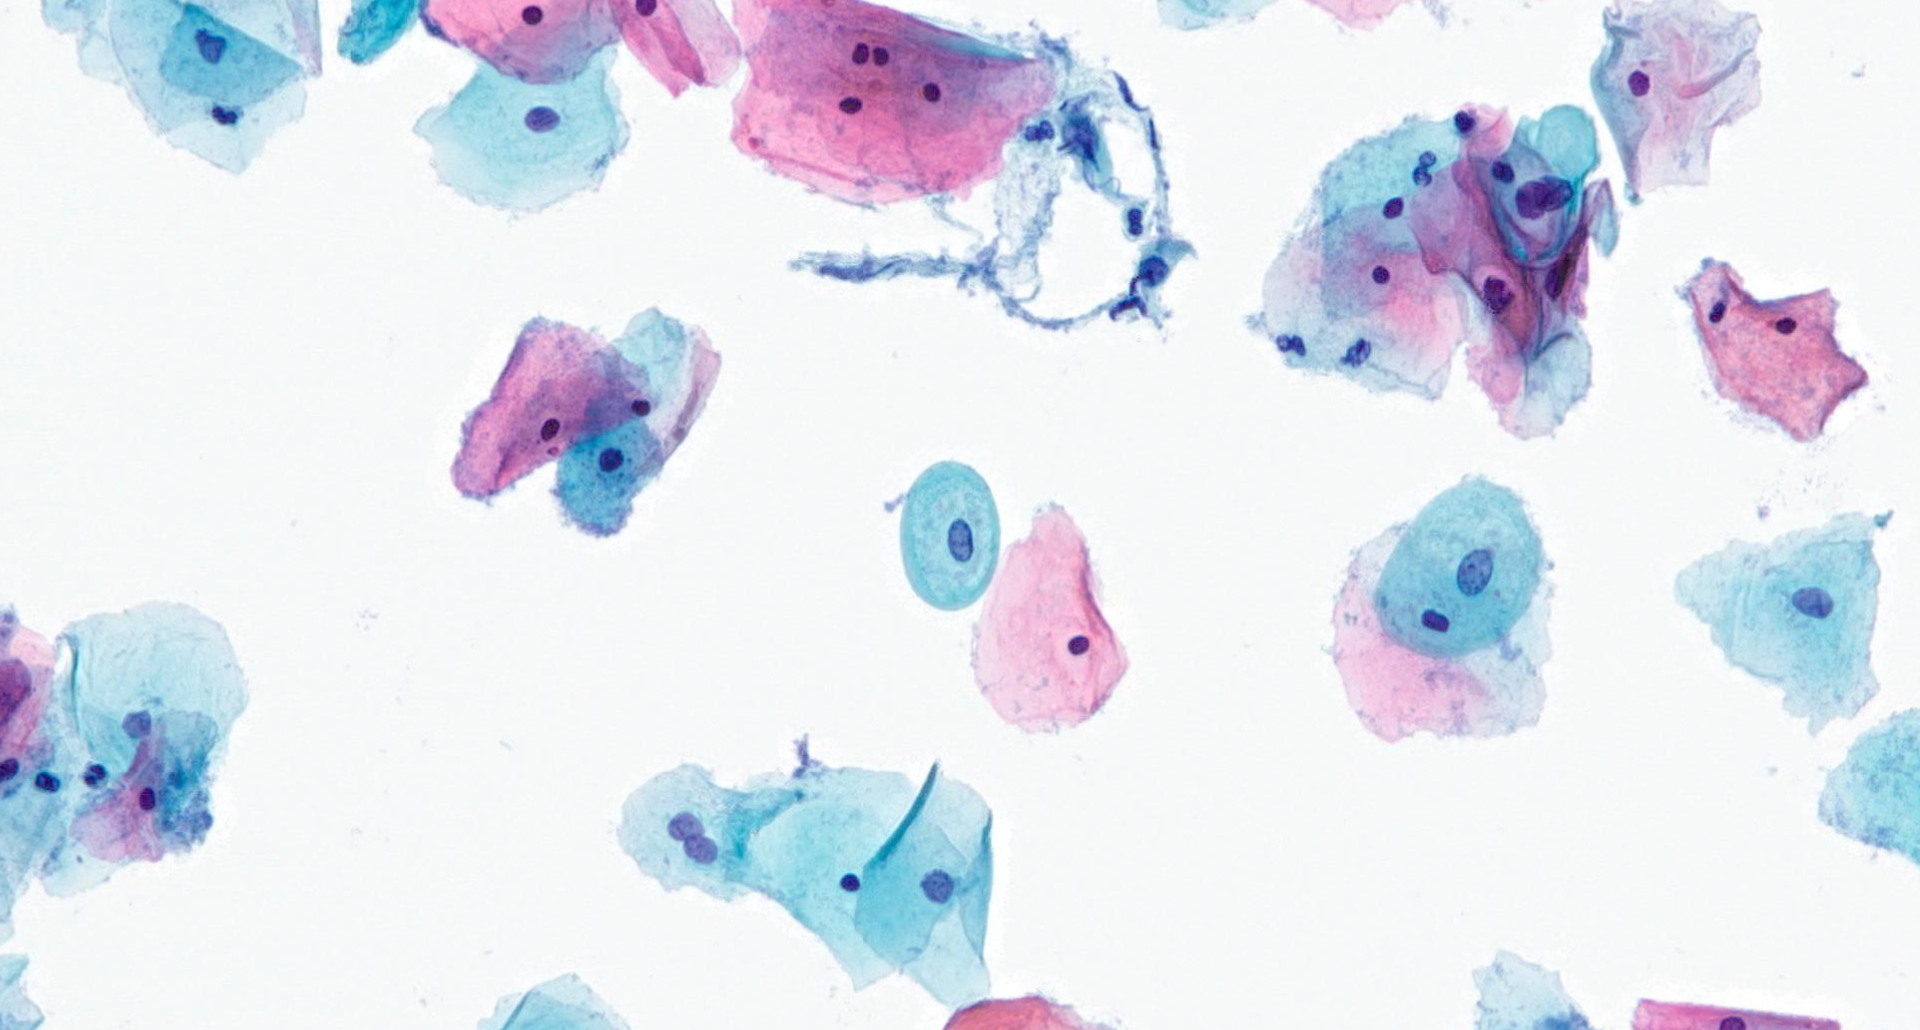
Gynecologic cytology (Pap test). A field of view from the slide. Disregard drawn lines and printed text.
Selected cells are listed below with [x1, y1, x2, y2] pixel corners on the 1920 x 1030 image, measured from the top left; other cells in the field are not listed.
- [392, 33, 650, 216]: intermediate squamous cell(s)
- [415, 295, 738, 545]: superficial squamous cell(s)
- [586, 715, 1042, 1017]: intermediate squamous cell(s)
- [722, 0, 1062, 221]: superficial squamous cell(s)
- [848, 446, 1008, 618]: parabasal cell(s)
- [1238, 76, 1665, 435]: atypical squamous cells of undetermined significance (ASC-US)
- [1365, 457, 1563, 679]: intermediate squamous cell(s)
- [1656, 476, 1900, 739]: intermediate squamous cell(s)
- [1674, 218, 1884, 444]: superficial squamous cell(s)